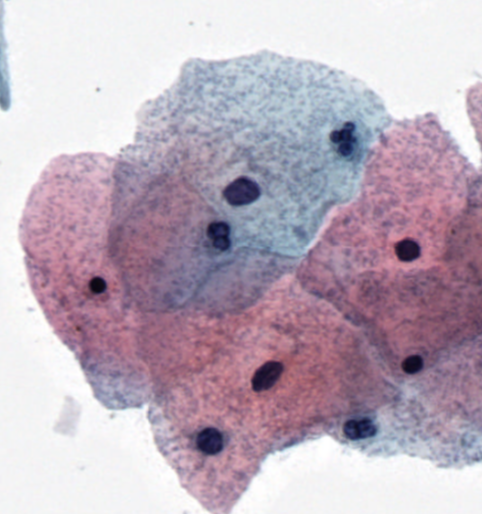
Gynecologic cytology (Pap test).
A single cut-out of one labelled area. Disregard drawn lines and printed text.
Superficial squamous cell(s). Category: normal cellular component.